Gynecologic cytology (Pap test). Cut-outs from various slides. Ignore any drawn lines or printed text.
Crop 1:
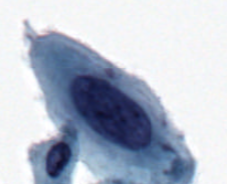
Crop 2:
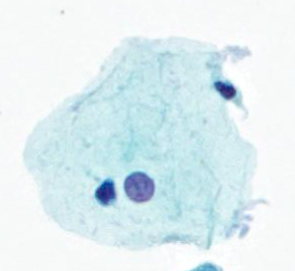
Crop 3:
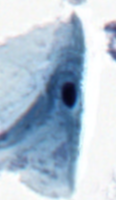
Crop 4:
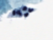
Crop 1: HSIL
Crop 2: intermediate squamous cell(s)
Crop 3: superficial squamous cell(s)
Crop 4: polymorphonuclear neutrophil(s)